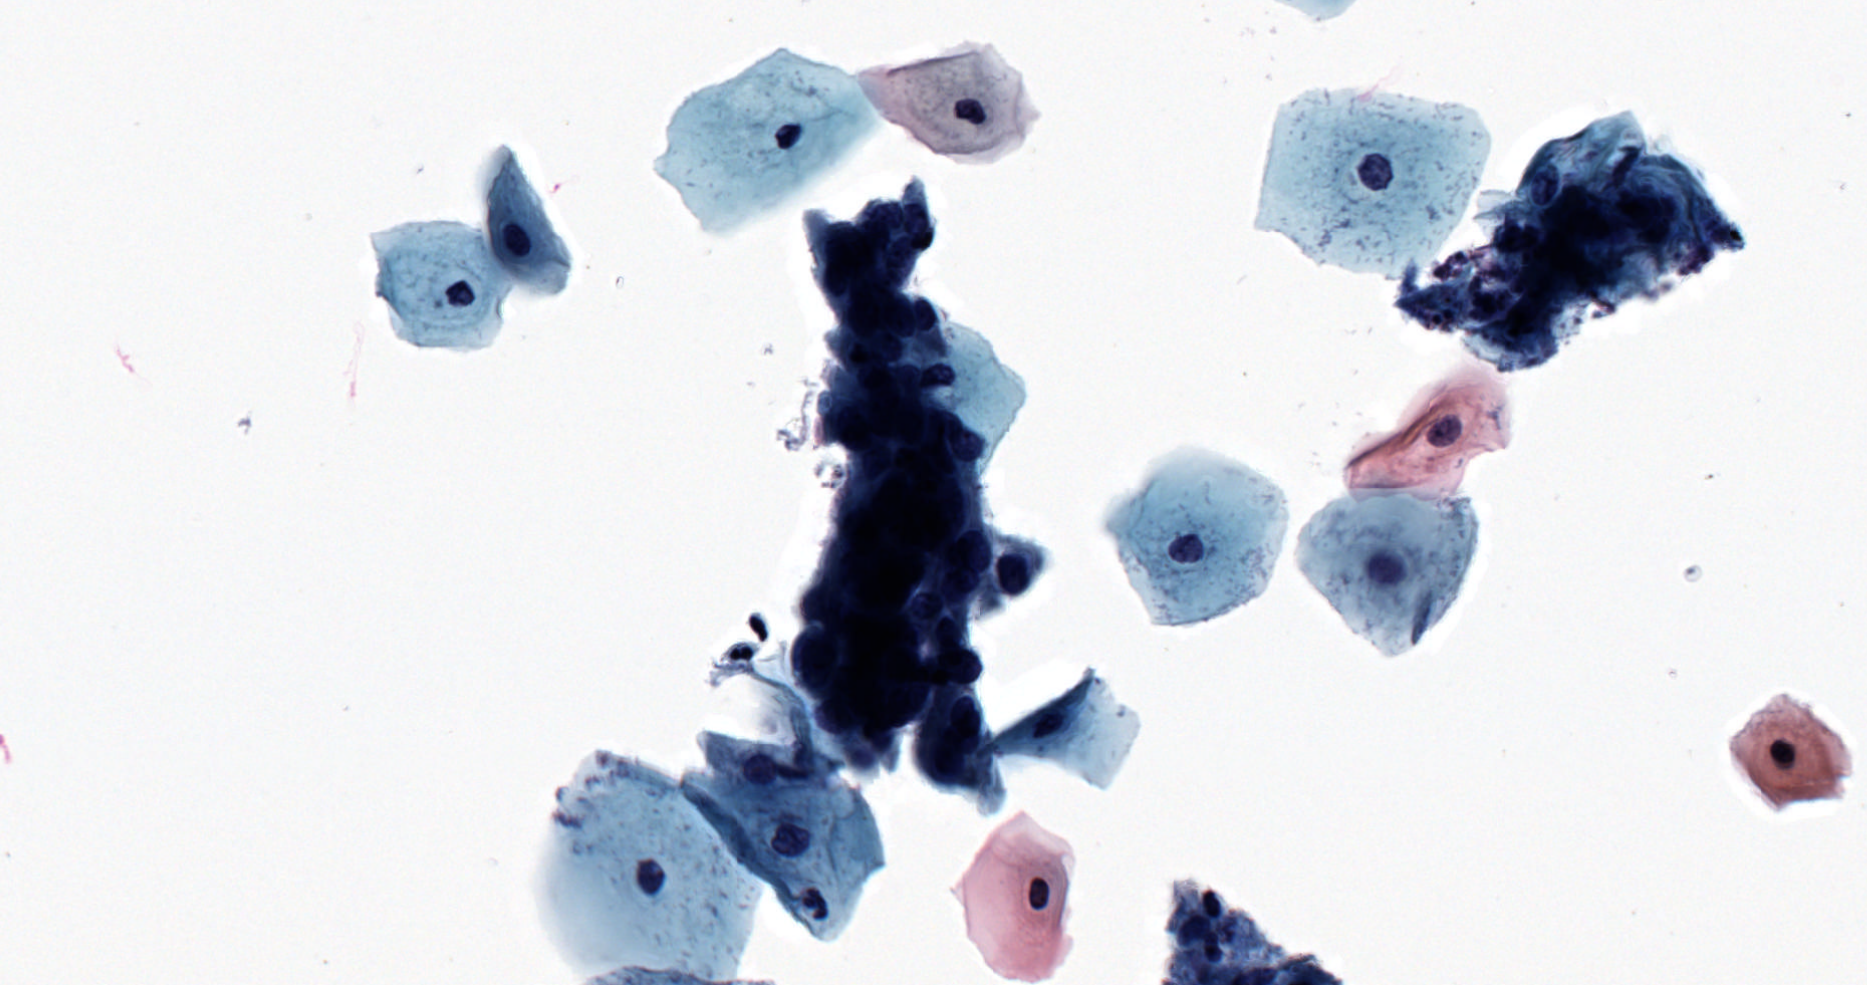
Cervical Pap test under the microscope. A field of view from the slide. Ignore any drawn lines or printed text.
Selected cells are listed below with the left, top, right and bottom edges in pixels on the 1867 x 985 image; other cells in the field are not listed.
- left=366, top=189, right=519, bottom=362: atypical squamous cells of undetermined significance (ASC-US)
- left=465, top=127, right=599, bottom=322: atypical squamous cells of undetermined significance (ASC-US)
- left=757, top=161, right=1053, bottom=810: endocervical cell(s)
- left=935, top=797, right=1131, bottom=985: atypical squamous cells of undetermined significance (ASC-US)
- left=1324, top=349, right=1562, bottom=512: atypical squamous cells of undetermined significance (ASC-US)
- left=1707, top=660, right=1860, bottom=821: atypical squamous cells of undetermined significance (ASC-US)